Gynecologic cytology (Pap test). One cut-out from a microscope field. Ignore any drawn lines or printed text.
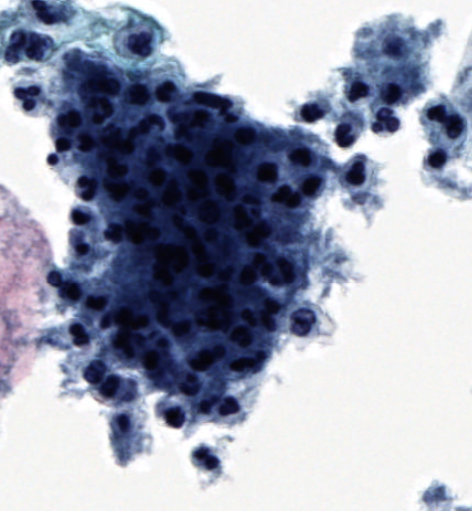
{"finding": "neutrophil(s)"}